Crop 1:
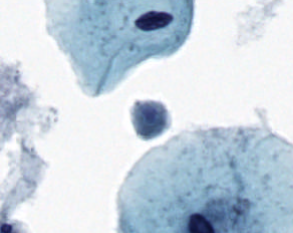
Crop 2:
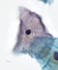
Pap test, light microscopy.
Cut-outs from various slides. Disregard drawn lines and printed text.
{"crop_1": "Trichomonas vaginalis", "crop_2": "superficial squamous cell(s)"}